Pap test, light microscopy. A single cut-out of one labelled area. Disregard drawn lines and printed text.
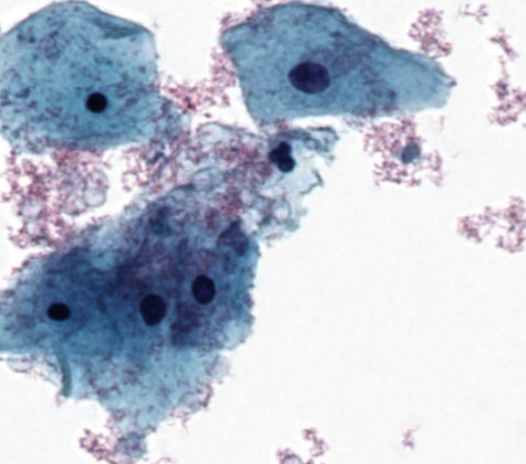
Finding: intermediate squamous cell(s)
Category: normal cellular component